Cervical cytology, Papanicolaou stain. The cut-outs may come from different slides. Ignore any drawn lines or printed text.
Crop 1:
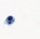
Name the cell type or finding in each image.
The finding here is neutrophil(s).
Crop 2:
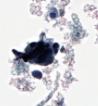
Read as high-grade squamous intraepithelial lesion (HSIL).
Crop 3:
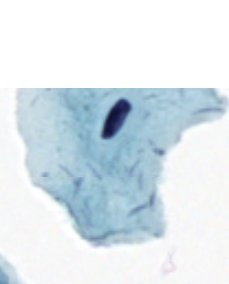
This shows intermediate squamous cell(s).
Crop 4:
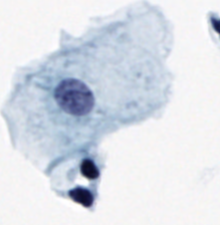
The finding here is intermediate squamous cell(s).
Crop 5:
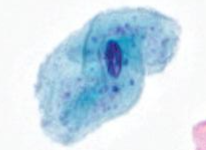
Interpretation: intermediate squamous cell(s).